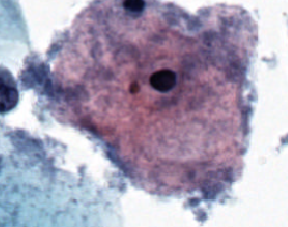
Papanicolaou-stained cervical cytology.
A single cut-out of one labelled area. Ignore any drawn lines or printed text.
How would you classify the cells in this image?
Interpretation: Gardnerella vaginalis (shift in flora suggestive of bacterial vaginosis).